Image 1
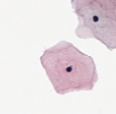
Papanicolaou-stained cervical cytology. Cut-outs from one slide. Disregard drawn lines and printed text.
Seen here: superficial squamous cell(s) (category: normal cellular component).
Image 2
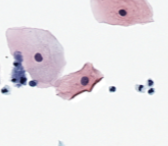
Superficial squamous cell(s).
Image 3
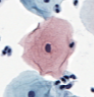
The finding here is superficial squamous cell(s).
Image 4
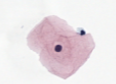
The finding here is superficial squamous cell(s).
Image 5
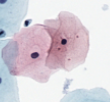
Superficial squamous cell(s). Category: normal cellular component.
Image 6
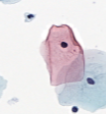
Superficial squamous cell(s).
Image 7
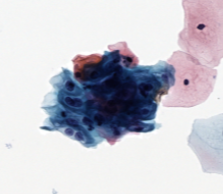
Interpretation: low-grade squamous intraepithelial lesion (LSIL).
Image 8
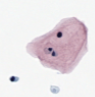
The finding here is superficial squamous cell(s).